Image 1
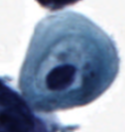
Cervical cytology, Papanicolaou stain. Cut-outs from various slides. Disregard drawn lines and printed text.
The finding here is squamous metaplasia.
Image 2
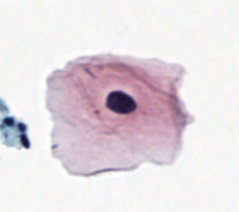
The finding here is superficial squamous cell(s).
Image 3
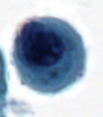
This shows atypical squamous cells, cannot exclude HSIL (ASC-H).
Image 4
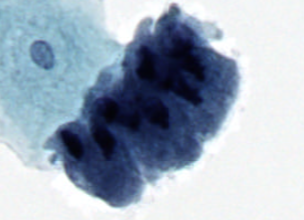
Read as endocervical cell(s).
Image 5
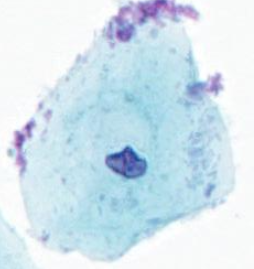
The finding here is Gardnerella vaginalis (shift in flora suggestive of bacterial vaginosis).
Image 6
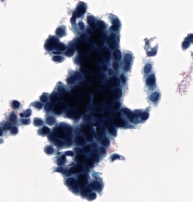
Atypical squamous cells, cannot exclude HSIL (ASC-H). Category: epithelial cell abnormality, squamous.